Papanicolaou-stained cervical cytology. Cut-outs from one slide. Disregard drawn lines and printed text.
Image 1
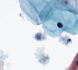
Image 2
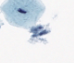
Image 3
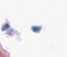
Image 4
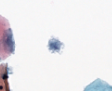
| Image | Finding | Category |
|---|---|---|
| 1 | Trichomonas vaginalis | organism |
| 2 | Trichomonas vaginalis | organism |
| 3 | Trichomonas vaginalis | organism |
| 4 | Trichomonas vaginalis | organism |